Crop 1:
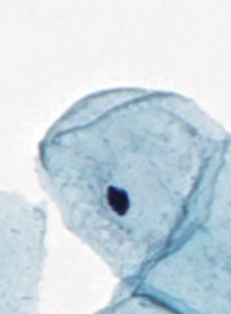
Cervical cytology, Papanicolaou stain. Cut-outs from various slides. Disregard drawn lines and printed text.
Finding: superficial squamous cell(s)
Category: normal cellular component
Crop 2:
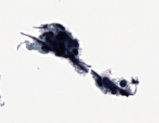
Finding: HSIL
Category: epithelial cell abnormality, squamous
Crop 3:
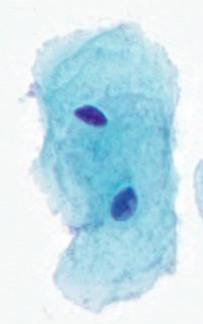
Finding: intermediate squamous cell(s)
Category: normal cellular component